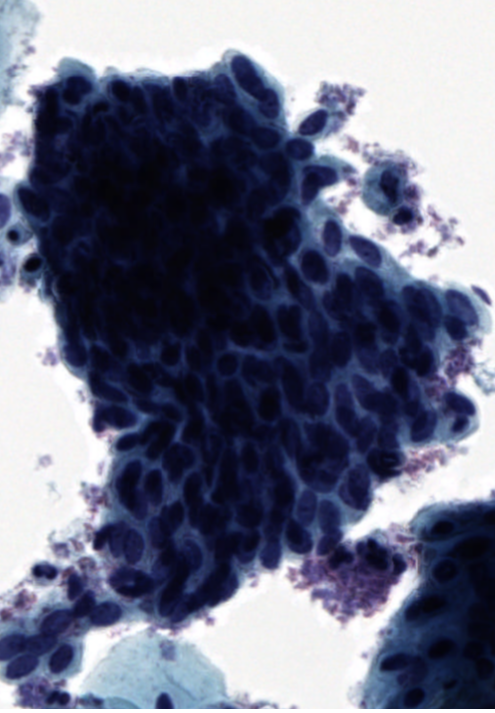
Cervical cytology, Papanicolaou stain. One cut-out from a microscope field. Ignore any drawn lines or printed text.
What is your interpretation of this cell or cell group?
Seen here: high-grade squamous intraepithelial lesion (HSIL) (category: epithelial cell abnormality, squamous).